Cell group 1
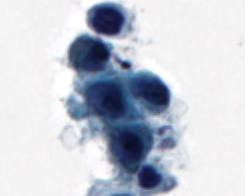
Cervical Pap test under the microscope.
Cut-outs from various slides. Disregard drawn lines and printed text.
Finding: HSIL
Category: epithelial cell abnormality, squamous
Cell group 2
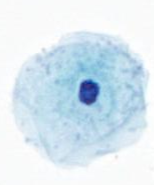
Finding: intermediate squamous cell(s)
Category: normal cellular component